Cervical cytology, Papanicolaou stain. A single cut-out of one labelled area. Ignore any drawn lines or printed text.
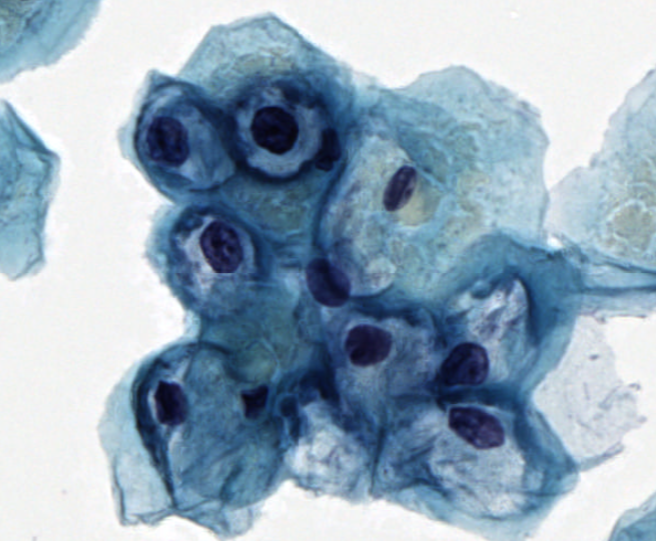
The finding here is low-grade squamous intraepithelial lesion (LSIL).